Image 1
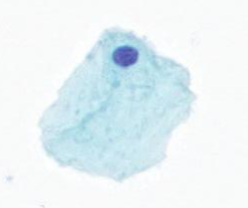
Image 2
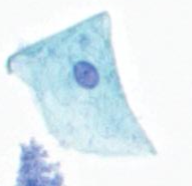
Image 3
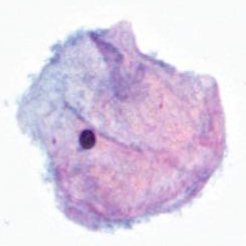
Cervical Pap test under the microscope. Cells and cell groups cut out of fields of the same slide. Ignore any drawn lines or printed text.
Image 1: intermediate squamous cell(s)
Image 2: intermediate squamous cell(s)
Image 3: superficial squamous cell(s)